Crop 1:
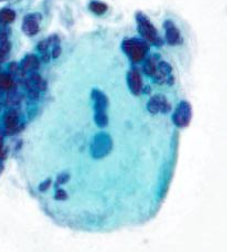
Gynecologic cytology (Pap test).
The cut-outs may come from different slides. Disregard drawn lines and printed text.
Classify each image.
Superficial squamous cell(s).
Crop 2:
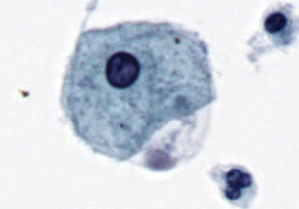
Read as ASC-US.
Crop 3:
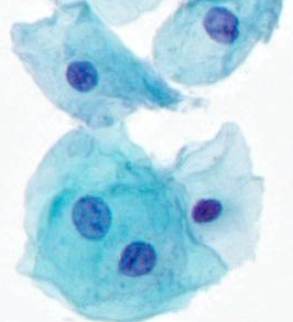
Seen here: intermediate squamous cell(s) (category: normal cellular component).
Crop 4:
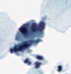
Read as endocervical glandular cell(s).
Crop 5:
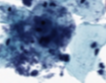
Gardnerella vaginalis. Category: organism.
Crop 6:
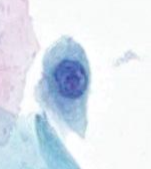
Seen here: squamous metaplasia (category: non-neoplastic finding).
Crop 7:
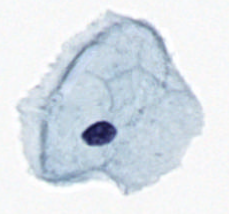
Interpretation: intermediate squamous cell(s).
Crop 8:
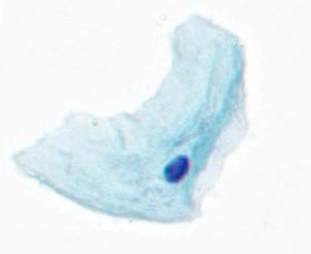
Seen here: superficial squamous cell(s) (category: normal cellular component).